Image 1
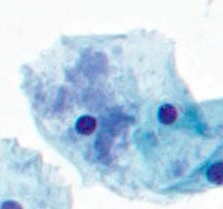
Pap test, light microscopy.
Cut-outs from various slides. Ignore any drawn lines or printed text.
Shift in flora suggestive of bacterial vaginosis. Category: organism.
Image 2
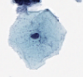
This shows intermediate squamous cell(s).
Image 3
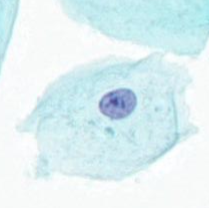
Interpretation: intermediate squamous cell(s).